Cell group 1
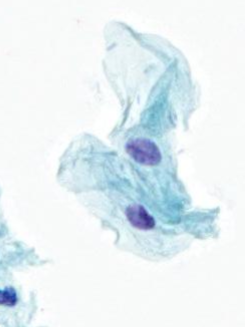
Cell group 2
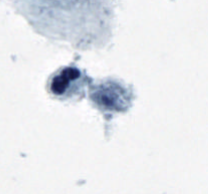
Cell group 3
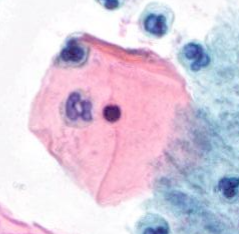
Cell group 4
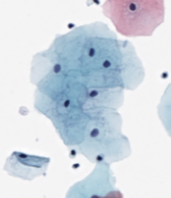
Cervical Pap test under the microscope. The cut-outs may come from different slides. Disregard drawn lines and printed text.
Cell group 1: intermediate squamous cell(s)
Cell group 2: Trichomonas vaginalis
Cell group 3: superficial squamous cell(s)
Cell group 4: intermediate squamous cell(s)